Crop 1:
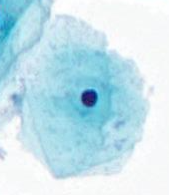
Papanicolaou-stained cervical cytology.
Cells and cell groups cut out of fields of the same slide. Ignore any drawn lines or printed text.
Finding: superficial squamous cell(s)
Category: normal cellular component
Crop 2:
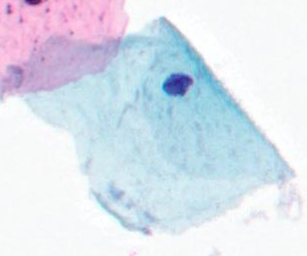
Finding: intermediate squamous cell(s)
Category: normal cellular component
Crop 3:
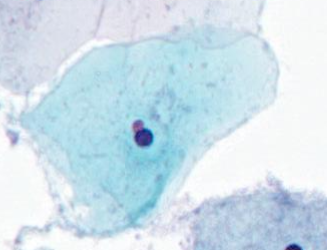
Finding: superficial squamous cell(s)
Category: normal cellular component
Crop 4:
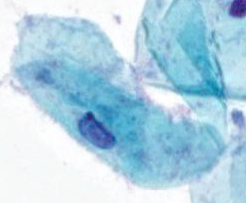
Finding: intermediate squamous cell(s)
Category: normal cellular component
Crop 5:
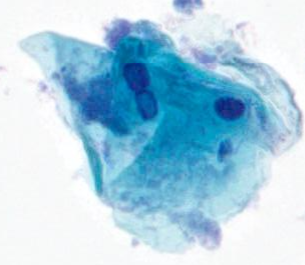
Finding: shift in flora suggestive of bacterial vaginosis
Category: organism